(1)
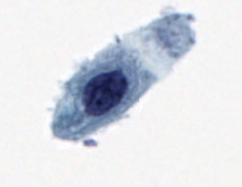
Gynecologic cytology (Pap test).
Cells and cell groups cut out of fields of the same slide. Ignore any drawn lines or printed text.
Interpretation: squamous metaplasia.
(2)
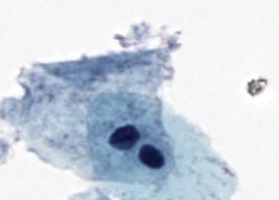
Intermediate squamous cell(s). Category: normal cellular component.
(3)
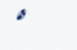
Polymorphonuclear neutrophil(s).
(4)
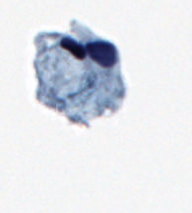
Read as intermediate squamous cell(s).
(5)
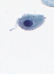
This shows parabasal cell(s).
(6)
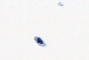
Read as polymorphonuclear neutrophil(s).